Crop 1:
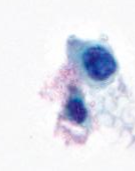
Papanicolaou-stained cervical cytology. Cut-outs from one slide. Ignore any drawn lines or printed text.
Read as HSIL.
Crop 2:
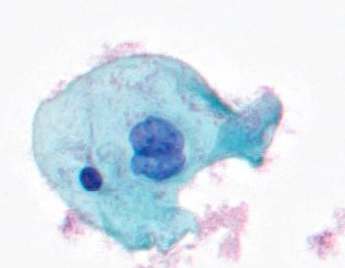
LSIL. Category: epithelial cell abnormality, squamous.